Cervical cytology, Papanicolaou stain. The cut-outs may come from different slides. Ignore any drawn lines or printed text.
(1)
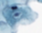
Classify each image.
The finding here is squamous cell(s) with a perinuclear halo.
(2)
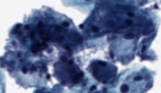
Interpretation: Gardnerella vaginalis (shift in flora suggestive of bacterial vaginosis).
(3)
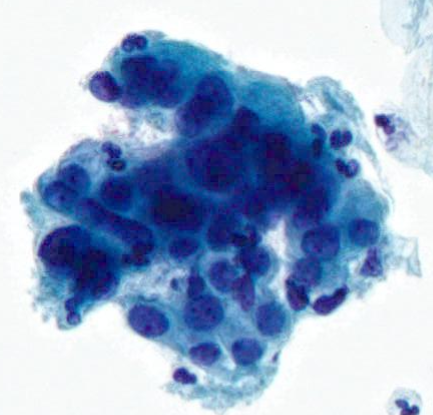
Interpretation: adenocarcinoma in situ (AIS).
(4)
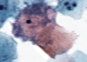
Read as superficial squamous cell(s).
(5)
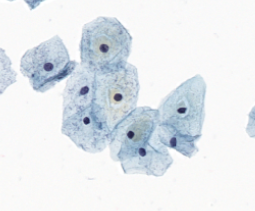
Intermediate squamous cell(s).
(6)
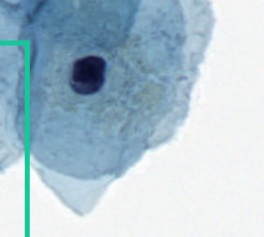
Interpretation: intermediate squamous cell(s).
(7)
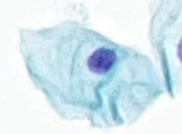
Read as ASC-US.
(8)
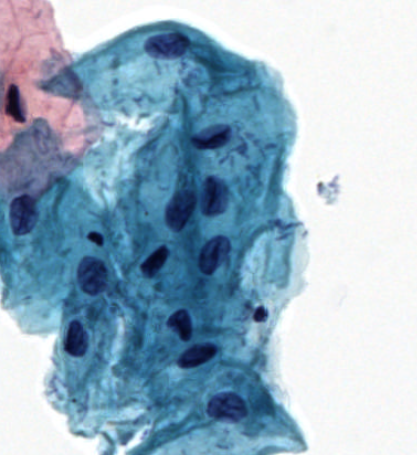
The finding here is intermediate squamous cell(s).